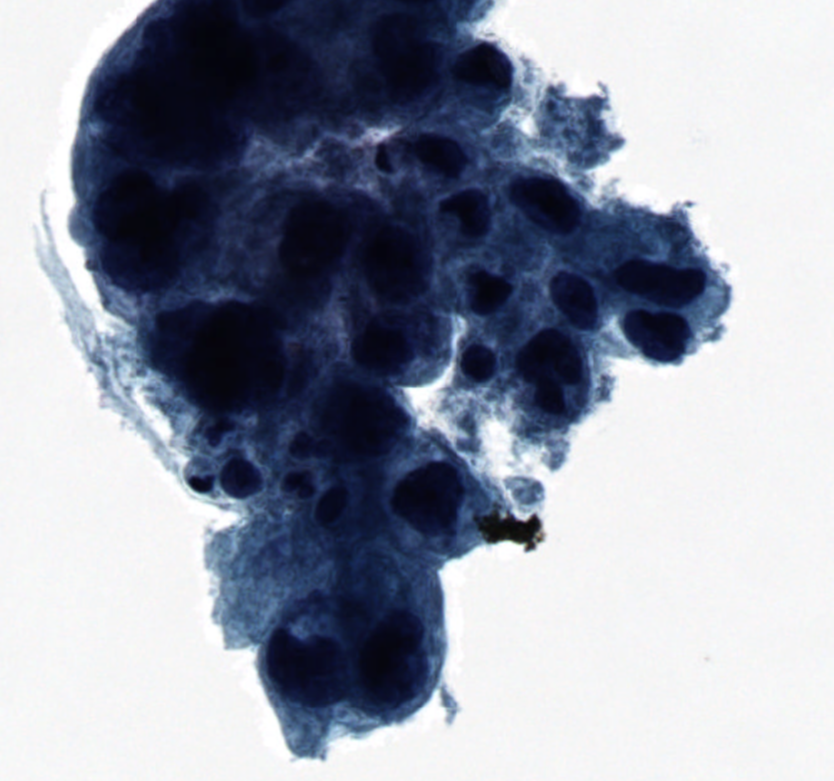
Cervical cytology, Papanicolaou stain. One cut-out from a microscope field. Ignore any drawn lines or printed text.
The finding here is HSIL.